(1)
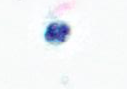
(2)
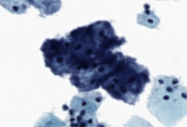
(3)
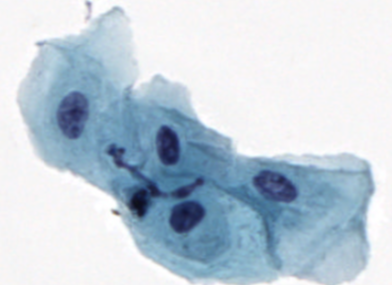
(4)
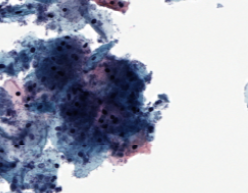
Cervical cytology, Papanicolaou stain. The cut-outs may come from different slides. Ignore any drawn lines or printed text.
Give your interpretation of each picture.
Image 1: polymorphonuclear neutrophil(s)
Image 2: shift in flora suggestive of bacterial vaginosis
Image 3: intermediate squamous cell(s)
Image 4: shift in flora suggestive of bacterial vaginosis